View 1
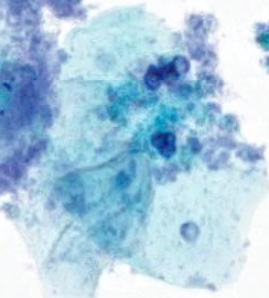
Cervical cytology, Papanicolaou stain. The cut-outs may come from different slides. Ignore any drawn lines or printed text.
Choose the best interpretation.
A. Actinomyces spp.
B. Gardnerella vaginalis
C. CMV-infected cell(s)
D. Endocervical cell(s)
B. Gardnerella vaginalis
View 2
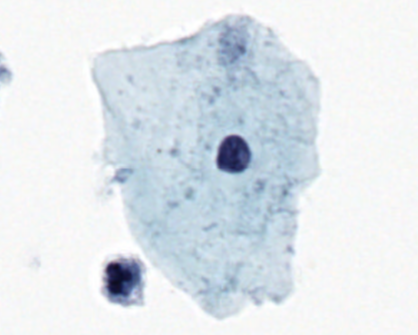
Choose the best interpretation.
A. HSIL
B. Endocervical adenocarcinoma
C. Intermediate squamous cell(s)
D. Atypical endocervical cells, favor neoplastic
C. Intermediate squamous cell(s)